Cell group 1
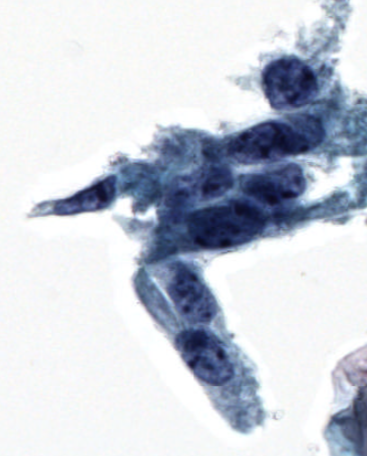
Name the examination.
Papanicolaou-stained cervical cytology.
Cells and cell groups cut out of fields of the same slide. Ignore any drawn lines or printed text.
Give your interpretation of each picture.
The finding here is atypical glandular cells, favor neoplastic.
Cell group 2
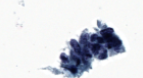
This shows atypical glandular cells, favor neoplastic.
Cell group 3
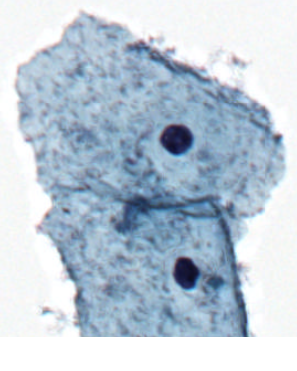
Intermediate squamous cell(s).
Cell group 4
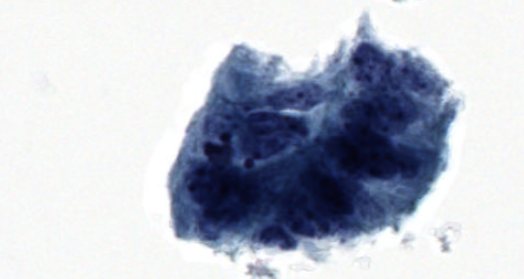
Seen here: atypical glandular cells, favor neoplastic (category: epithelial cell abnormality, glandular).
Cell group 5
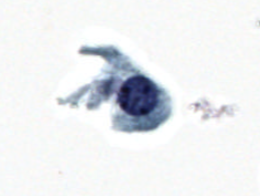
The finding here is parabasal cell(s).